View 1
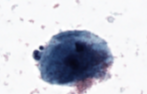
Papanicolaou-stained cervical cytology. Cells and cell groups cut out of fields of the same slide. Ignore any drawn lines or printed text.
This shows Gardnerella vaginalis.
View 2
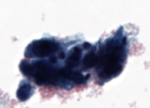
Read as cell(s) infected with herpes simplex virus (HSV).
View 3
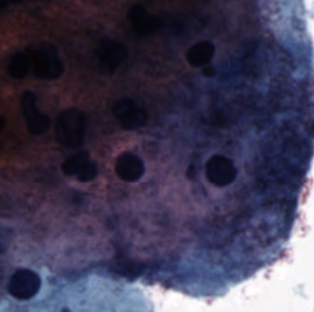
Seen here: Gardnerella vaginalis (category: organism).
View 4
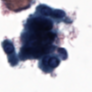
The finding here is cell(s) infected with herpes simplex virus (HSV).
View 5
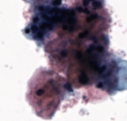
Interpretation: Gardnerella vaginalis.
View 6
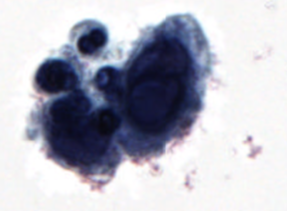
The finding here is cell(s) infected with herpes simplex virus (HSV).